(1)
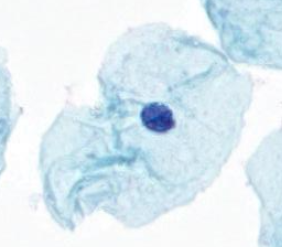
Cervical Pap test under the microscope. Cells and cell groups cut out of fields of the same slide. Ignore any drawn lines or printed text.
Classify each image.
This shows intermediate squamous cell(s).
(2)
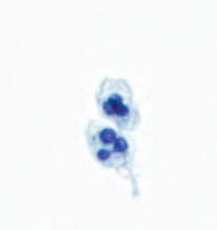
The finding here is neutrophil(s).
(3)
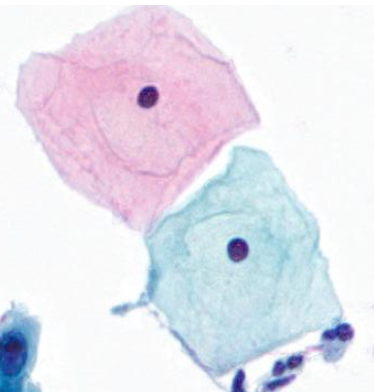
Superficial squamous cell(s). Category: normal cellular component.